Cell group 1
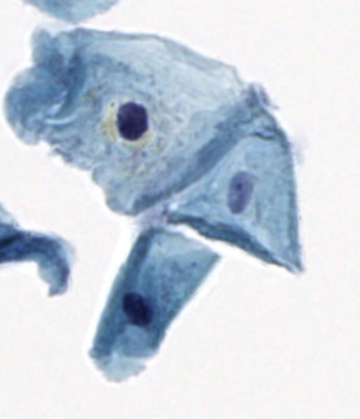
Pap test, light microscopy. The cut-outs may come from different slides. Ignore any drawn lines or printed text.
Finding: intermediate squamous cell(s)
Category: normal cellular component
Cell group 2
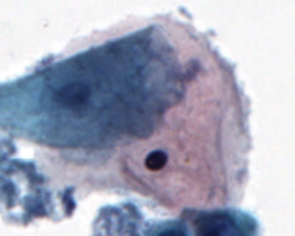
Finding: superficial squamous cell(s)
Category: normal cellular component